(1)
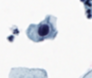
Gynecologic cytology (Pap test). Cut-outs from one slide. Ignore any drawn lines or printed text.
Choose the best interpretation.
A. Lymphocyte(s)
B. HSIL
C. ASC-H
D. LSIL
D. LSIL
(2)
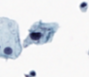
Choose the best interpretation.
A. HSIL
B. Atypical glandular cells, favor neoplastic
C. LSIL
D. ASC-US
C. LSIL
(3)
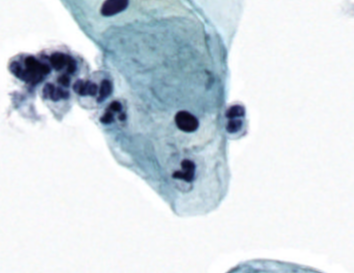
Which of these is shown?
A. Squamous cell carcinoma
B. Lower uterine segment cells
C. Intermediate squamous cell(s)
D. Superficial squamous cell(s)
D. Superficial squamous cell(s)